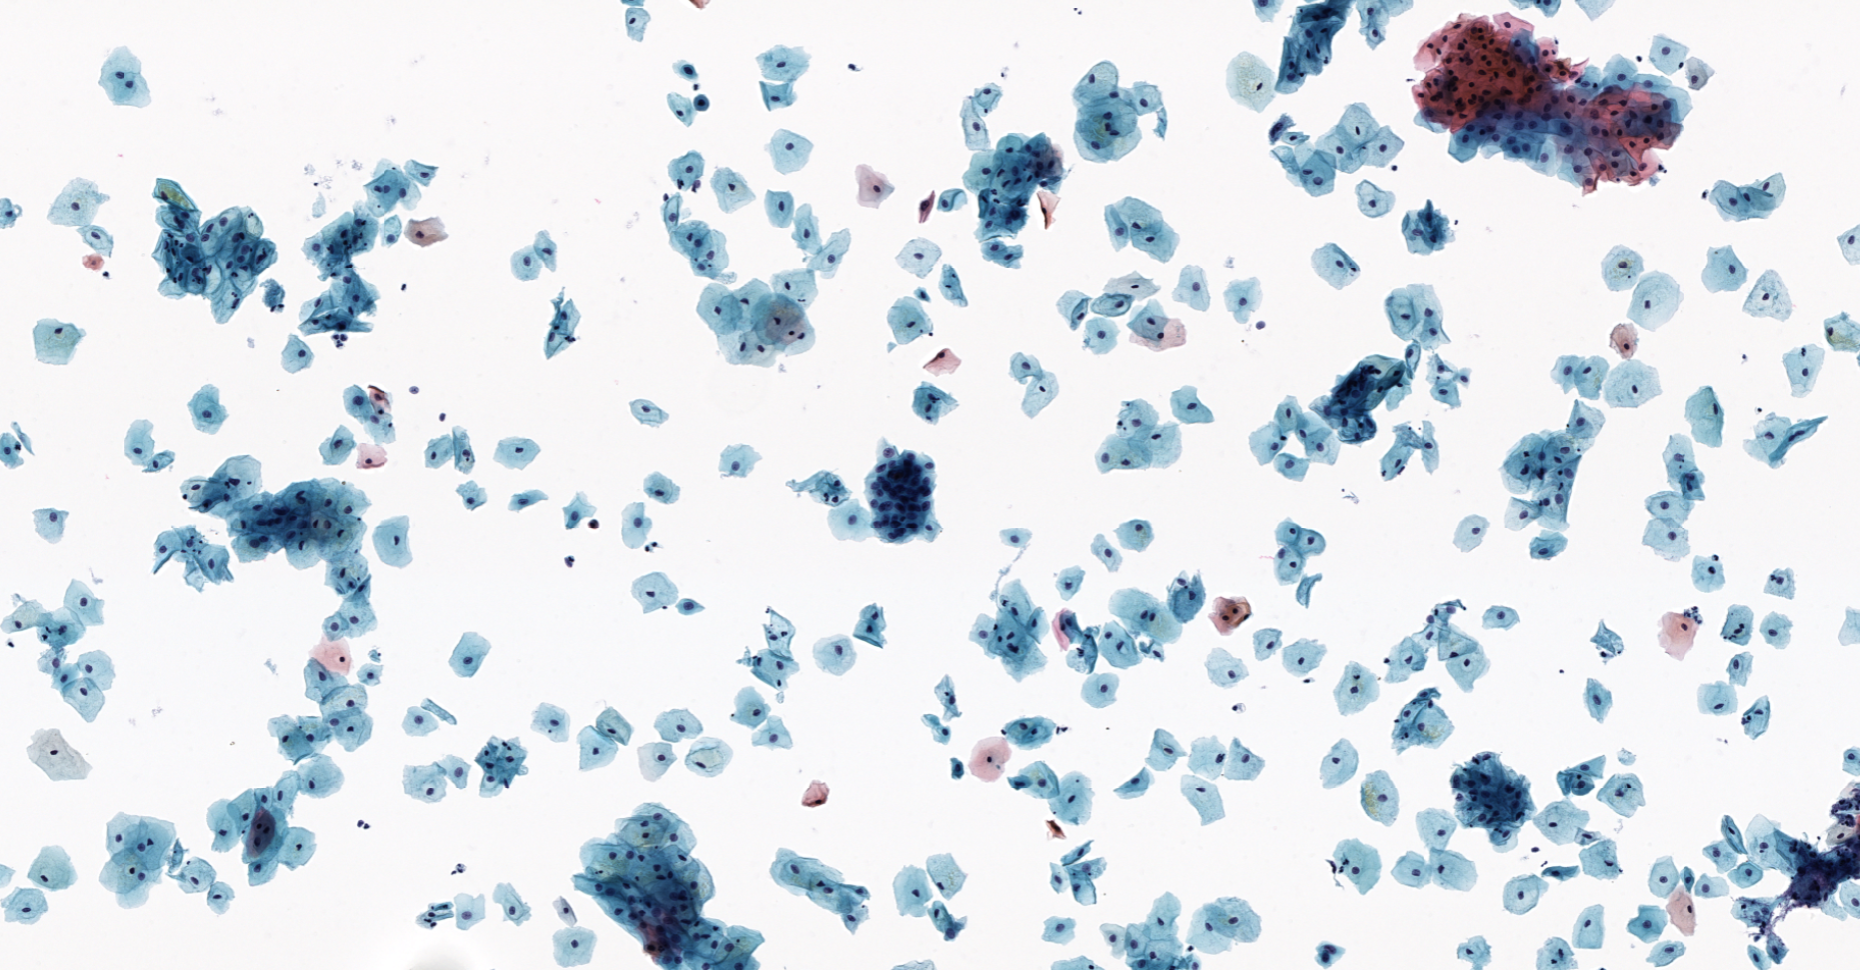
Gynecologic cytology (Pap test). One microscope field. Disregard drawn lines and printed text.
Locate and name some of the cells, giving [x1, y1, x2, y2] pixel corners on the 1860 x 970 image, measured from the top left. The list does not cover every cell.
1. HSIL: [839, 423, 979, 563]